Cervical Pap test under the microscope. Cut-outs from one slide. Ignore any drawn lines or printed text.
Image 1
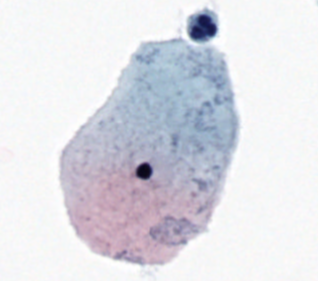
Finding: superficial squamous cell(s)
Category: normal cellular component
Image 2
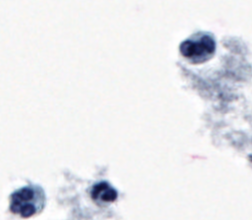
Finding: polymorphonuclear neutrophil(s)
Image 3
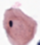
Finding: superficial squamous cell(s)
Category: normal cellular component
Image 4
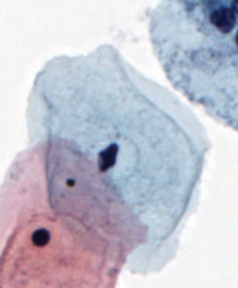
Finding: superficial squamous cell(s)
Category: normal cellular component
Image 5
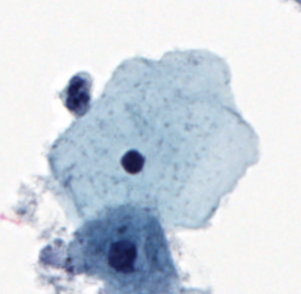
Finding: superficial squamous cell(s)
Category: normal cellular component
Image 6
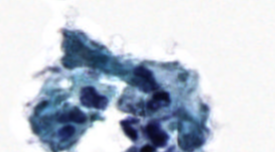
Finding: polymorphonuclear neutrophil(s)
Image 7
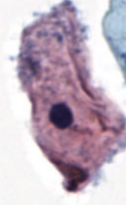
Finding: superficial squamous cell(s)
Category: normal cellular component
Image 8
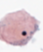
Finding: superficial squamous cell(s)
Category: normal cellular component